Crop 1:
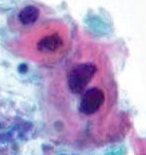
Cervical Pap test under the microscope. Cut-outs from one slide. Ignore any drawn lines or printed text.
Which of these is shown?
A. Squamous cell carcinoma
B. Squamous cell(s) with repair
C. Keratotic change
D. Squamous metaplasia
A. Squamous cell carcinoma
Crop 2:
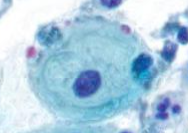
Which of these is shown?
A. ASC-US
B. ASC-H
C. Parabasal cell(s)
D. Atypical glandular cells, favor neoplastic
C. Parabasal cell(s)
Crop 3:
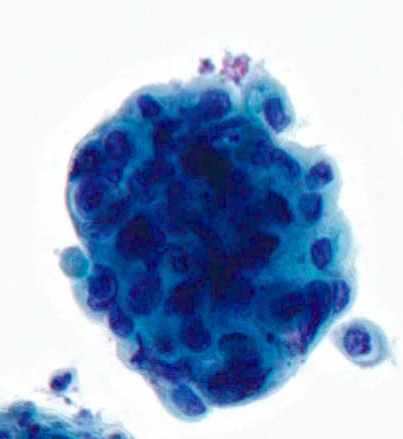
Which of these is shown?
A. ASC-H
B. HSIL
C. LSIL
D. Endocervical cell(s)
B. HSIL